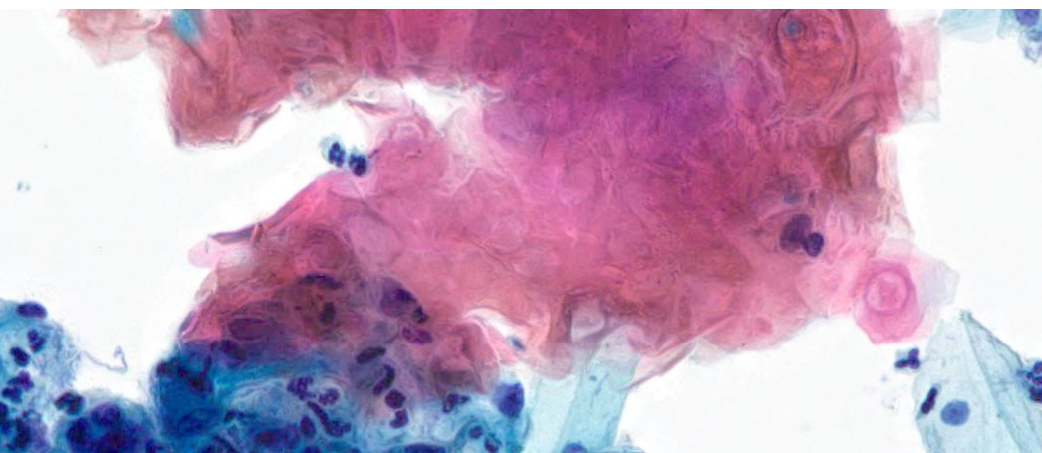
Gynecologic cytology (Pap test).
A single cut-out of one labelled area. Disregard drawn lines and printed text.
The finding here is keratotic change.